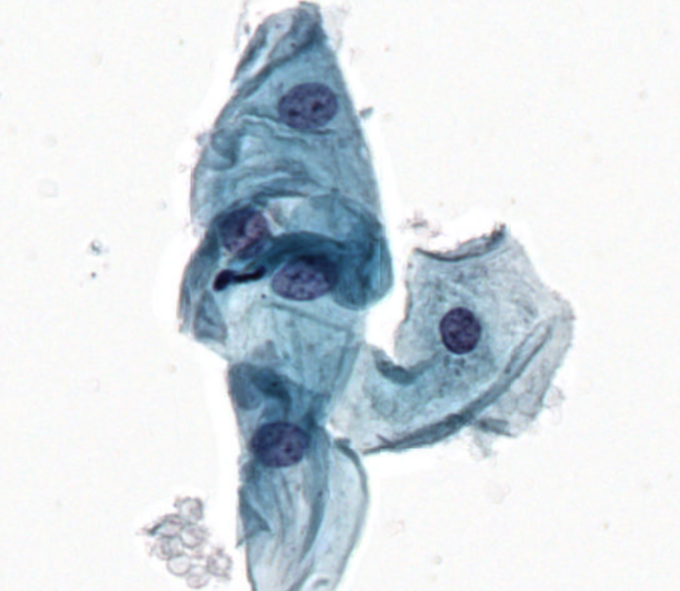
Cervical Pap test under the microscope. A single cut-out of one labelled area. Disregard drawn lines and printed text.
Intermediate squamous cell(s). Category: normal cellular component.